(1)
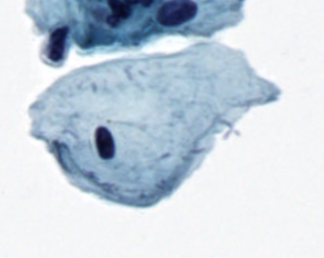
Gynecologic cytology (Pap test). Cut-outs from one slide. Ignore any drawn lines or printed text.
The finding here is superficial squamous cell(s).
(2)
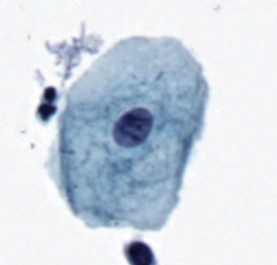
This shows intermediate squamous cell(s).